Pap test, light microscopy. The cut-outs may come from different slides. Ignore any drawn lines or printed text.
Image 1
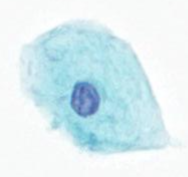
The finding here is intermediate squamous cell(s).
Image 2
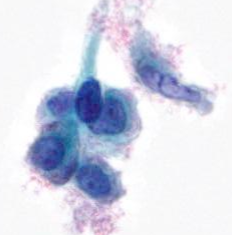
High-grade squamous intraepithelial lesion (HSIL).
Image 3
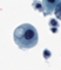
Interpretation: squamous metaplasia.
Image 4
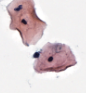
Read as superficial squamous cell(s).
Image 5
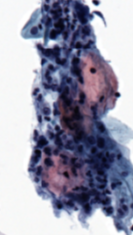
Neutrophil(s).
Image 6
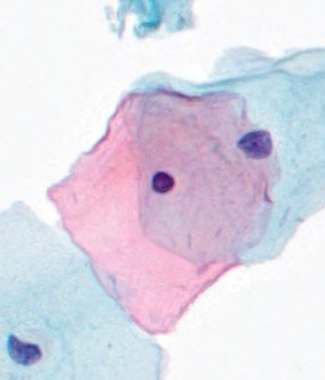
Seen here: superficial squamous cell(s) (category: normal cellular component).
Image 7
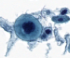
The finding here is parabasal cell(s).
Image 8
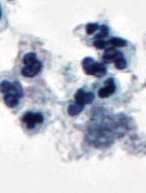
The finding here is neutrophil(s).